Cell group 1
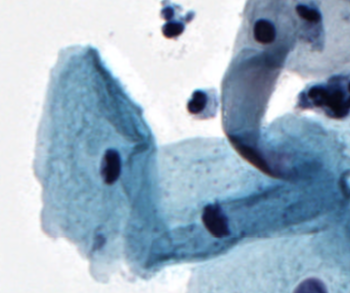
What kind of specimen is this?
Cervical Pap test under the microscope.
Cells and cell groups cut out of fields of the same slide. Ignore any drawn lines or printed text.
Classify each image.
Intermediate squamous cell(s).
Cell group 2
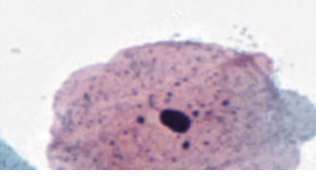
Superficial squamous cell(s).
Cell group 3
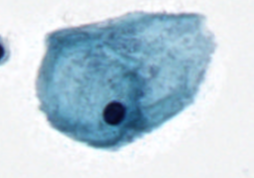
Superficial squamous cell(s).
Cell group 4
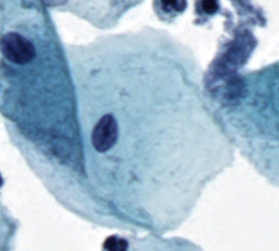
Intermediate squamous cell(s).
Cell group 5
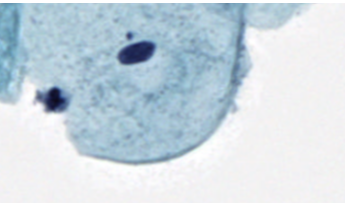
The finding here is superficial squamous cell(s).
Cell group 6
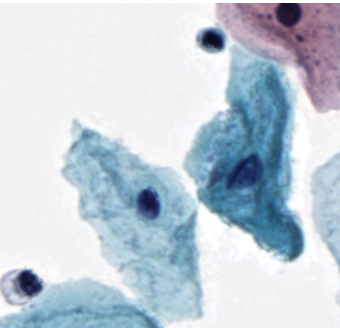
Interpretation: intermediate squamous cell(s).